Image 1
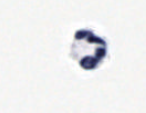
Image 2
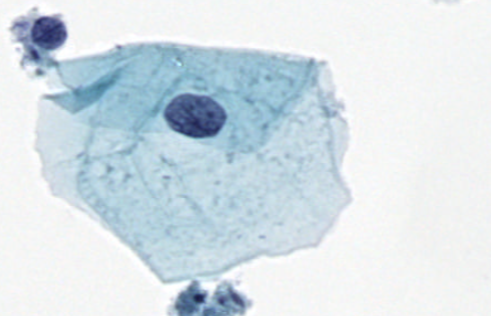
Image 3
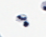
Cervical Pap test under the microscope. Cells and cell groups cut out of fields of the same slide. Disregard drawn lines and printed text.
Image 1: neutrophil(s)
Image 2: intermediate squamous cell(s)
Image 3: neutrophil(s)